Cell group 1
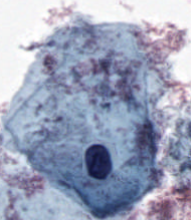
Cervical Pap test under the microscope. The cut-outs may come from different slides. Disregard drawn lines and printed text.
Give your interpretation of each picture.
Intermediate squamous cell(s). Category: normal cellular component.
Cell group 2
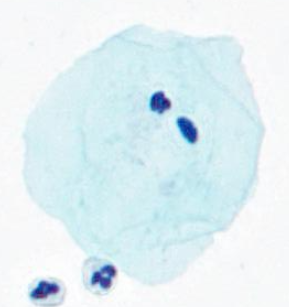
Seen here: superficial squamous cell(s) (category: normal cellular component).
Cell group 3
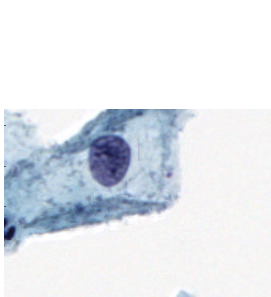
Intermediate squamous cell(s). Category: normal cellular component.
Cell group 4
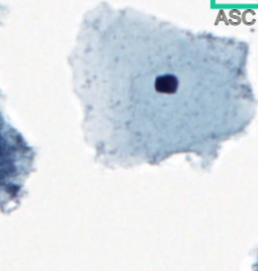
Seen here: intermediate squamous cell(s) (category: normal cellular component).
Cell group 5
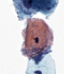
Superficial squamous cell(s). Category: normal cellular component.